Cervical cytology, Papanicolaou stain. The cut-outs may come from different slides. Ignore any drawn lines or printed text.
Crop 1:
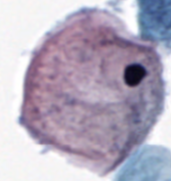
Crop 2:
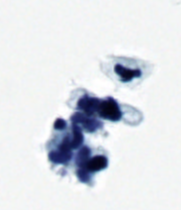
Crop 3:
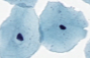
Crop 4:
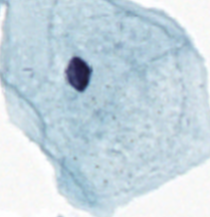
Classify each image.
Crop 1: superficial squamous cell(s)
Crop 2: neutrophil(s)
Crop 3: superficial squamous cell(s)
Crop 4: intermediate squamous cell(s)